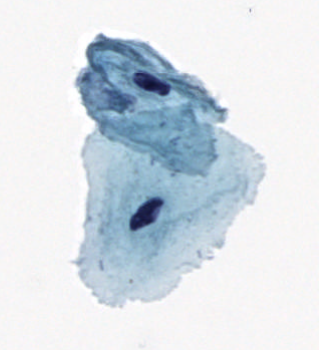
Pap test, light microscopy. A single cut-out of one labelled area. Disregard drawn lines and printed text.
{"finding": "superficial squamous cell(s)", "category": "normal cellular component"}